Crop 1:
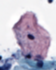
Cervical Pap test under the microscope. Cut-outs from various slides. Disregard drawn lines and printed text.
This shows superficial squamous cell(s).
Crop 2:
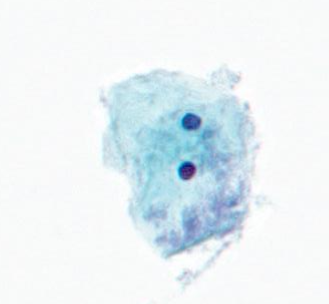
The finding here is superficial squamous cell(s).
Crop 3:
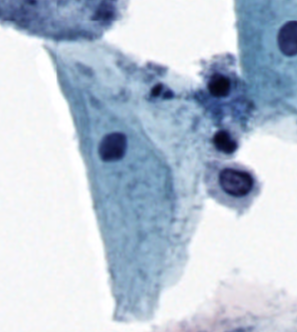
Superficial squamous cell(s).
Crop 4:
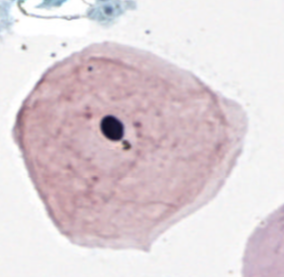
Interpretation: superficial squamous cell(s).
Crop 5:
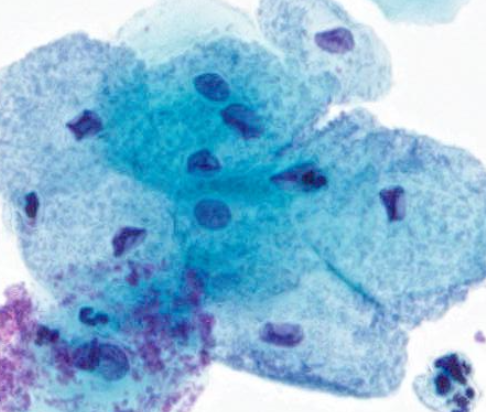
The finding here is Gardnerella vaginalis (shift in flora suggestive of bacterial vaginosis).
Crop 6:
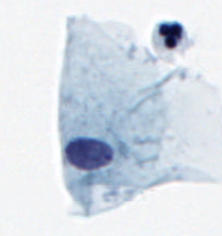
Intermediate squamous cell(s). Category: normal cellular component.
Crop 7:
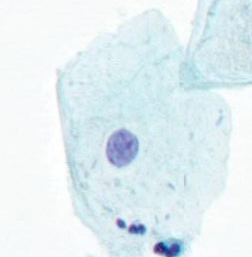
Read as intermediate squamous cell(s).
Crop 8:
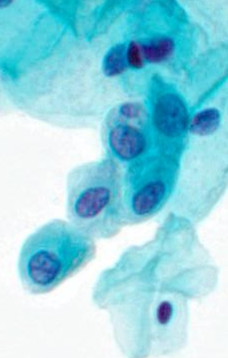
This shows squamous metaplasia.